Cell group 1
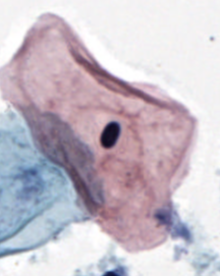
Cervical cytology, Papanicolaou stain.
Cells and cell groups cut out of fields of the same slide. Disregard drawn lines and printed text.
Superficial squamous cell(s).
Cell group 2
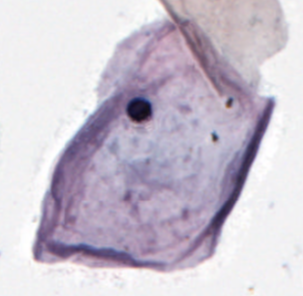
Read as superficial squamous cell(s).
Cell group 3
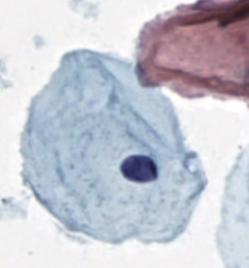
Intermediate squamous cell(s). Category: normal cellular component.
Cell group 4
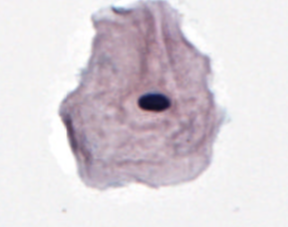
Superficial squamous cell(s).
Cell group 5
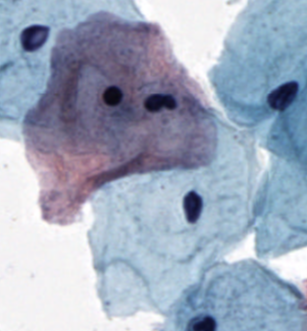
Superficial squamous cell(s). Category: normal cellular component.